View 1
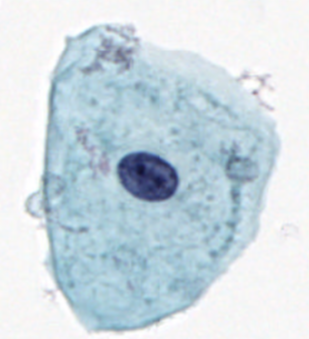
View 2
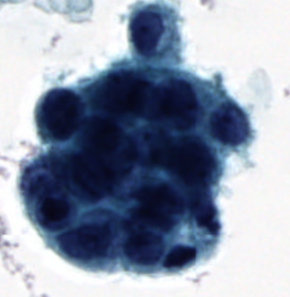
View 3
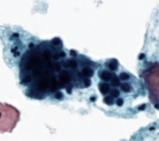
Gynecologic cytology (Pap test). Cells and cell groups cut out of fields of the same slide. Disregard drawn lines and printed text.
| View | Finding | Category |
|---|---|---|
| 1 | intermediate squamous cell(s) | normal cellular component |
| 2 | ASC-H | epithelial cell abnormality, squamous |
| 3 | endocervical glandular cell(s) | normal cellular component |